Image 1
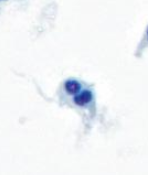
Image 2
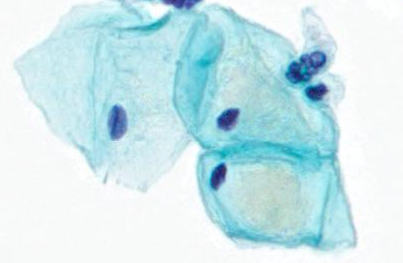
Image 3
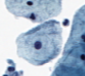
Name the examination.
Papanicolaou-stained cervical cytology.
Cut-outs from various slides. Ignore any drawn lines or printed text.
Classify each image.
Image 1: neutrophil(s)
Image 2: intermediate squamous cell(s)
Image 3: intermediate squamous cell(s)